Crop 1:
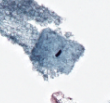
Cervical Pap test under the microscope.
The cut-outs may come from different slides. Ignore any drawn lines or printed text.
{"finding": "Gardnerella vaginalis", "category": "organism"}
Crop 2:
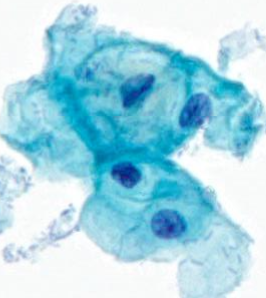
{"finding": "ASC-US", "category": "epithelial cell abnormality, squamous"}
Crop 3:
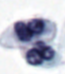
{"finding": "neutrophil(s)"}
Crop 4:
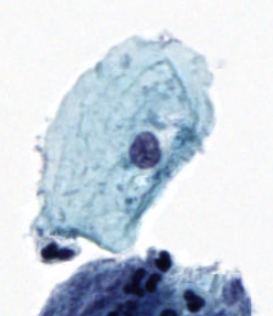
{"finding": "intermediate squamous cell(s)", "category": "normal cellular component"}
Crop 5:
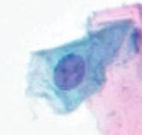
{"finding": "intermediate squamous cell(s)", "category": "normal cellular component"}